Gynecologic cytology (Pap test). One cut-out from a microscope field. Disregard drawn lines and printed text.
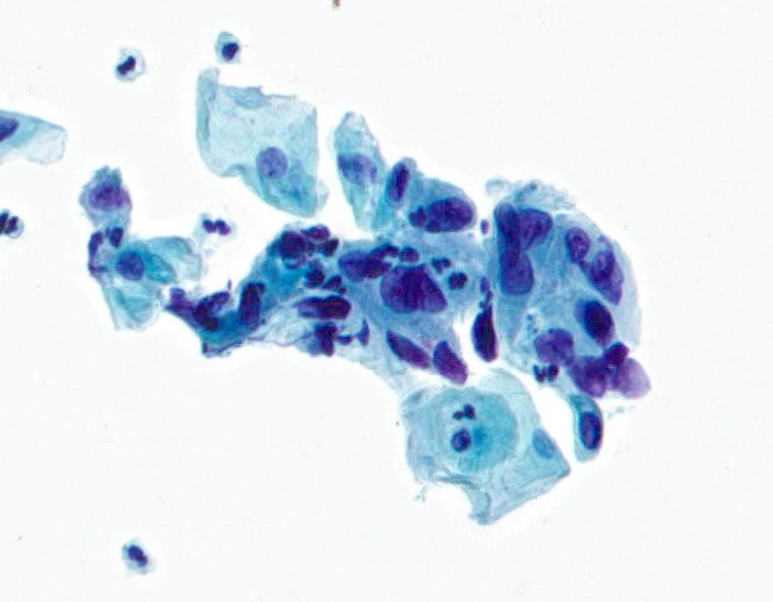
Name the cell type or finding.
Seen here: LSIL (category: epithelial cell abnormality, squamous).